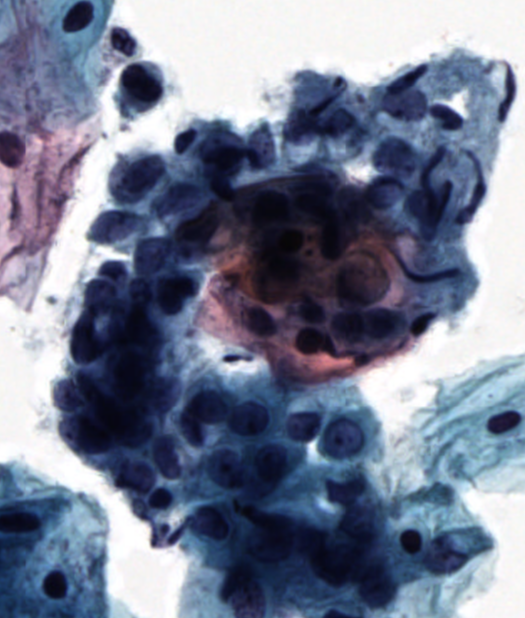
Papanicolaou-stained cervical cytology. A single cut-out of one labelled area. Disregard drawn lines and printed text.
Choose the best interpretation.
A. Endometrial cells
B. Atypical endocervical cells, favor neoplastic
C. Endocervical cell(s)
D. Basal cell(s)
C. Endocervical cell(s)